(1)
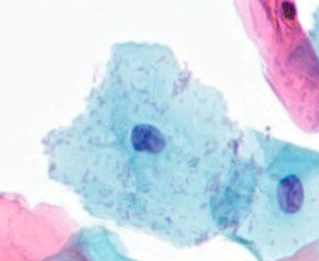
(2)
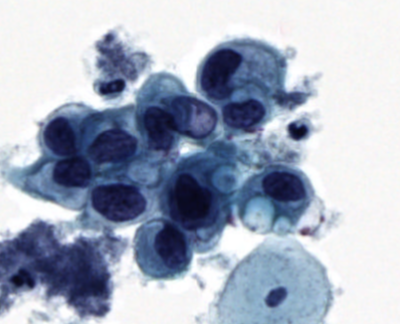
Cervical cytology, Papanicolaou stain.
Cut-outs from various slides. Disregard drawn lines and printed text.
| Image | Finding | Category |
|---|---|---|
| 1 | intermediate squamous cell(s) | normal cellular component |
| 2 | atypical squamous cells, cannot exclude HSIL (ASC-H) | epithelial cell abnormality, squamous |